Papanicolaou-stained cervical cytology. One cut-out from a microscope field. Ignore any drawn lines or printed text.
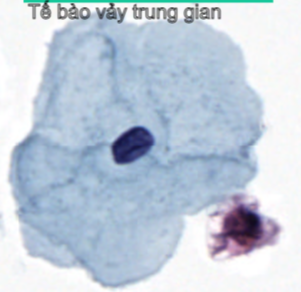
This shows intermediate squamous cell(s).